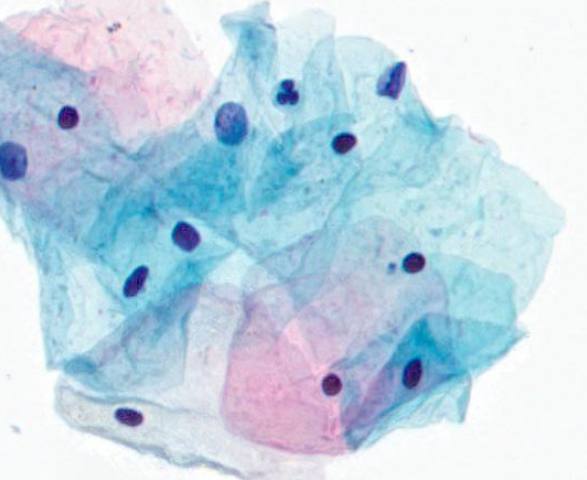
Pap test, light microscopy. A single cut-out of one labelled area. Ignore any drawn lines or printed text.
This shows superficial squamous cell(s).